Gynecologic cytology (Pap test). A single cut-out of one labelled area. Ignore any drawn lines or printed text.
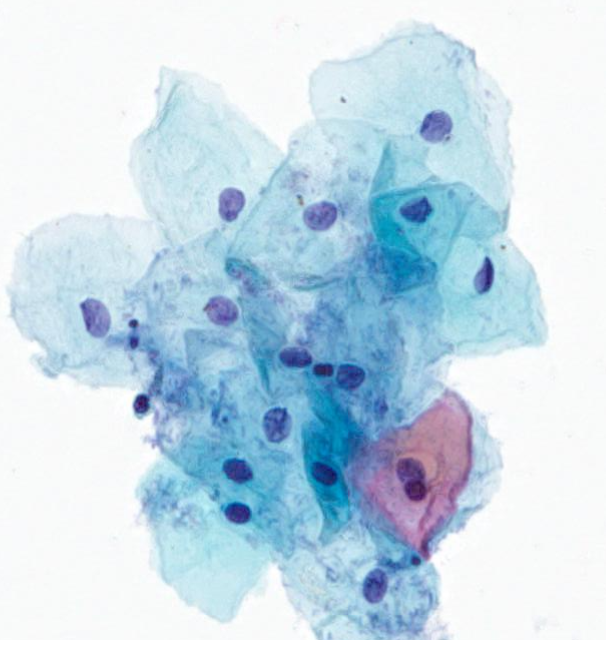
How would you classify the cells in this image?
Intermediate squamous cell(s). Category: normal cellular component.